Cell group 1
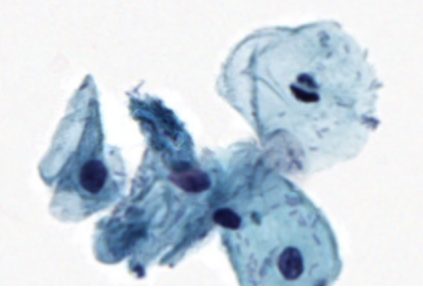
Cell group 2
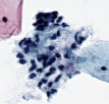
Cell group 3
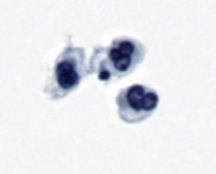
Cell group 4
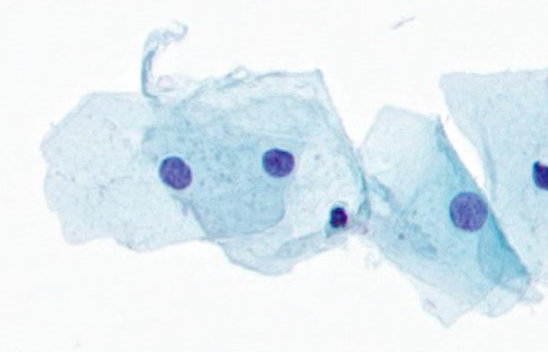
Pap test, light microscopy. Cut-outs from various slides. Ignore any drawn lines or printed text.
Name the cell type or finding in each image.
Cell group 1: intermediate squamous cell(s)
Cell group 2: neutrophil(s)
Cell group 3: neutrophil(s)
Cell group 4: intermediate squamous cell(s)